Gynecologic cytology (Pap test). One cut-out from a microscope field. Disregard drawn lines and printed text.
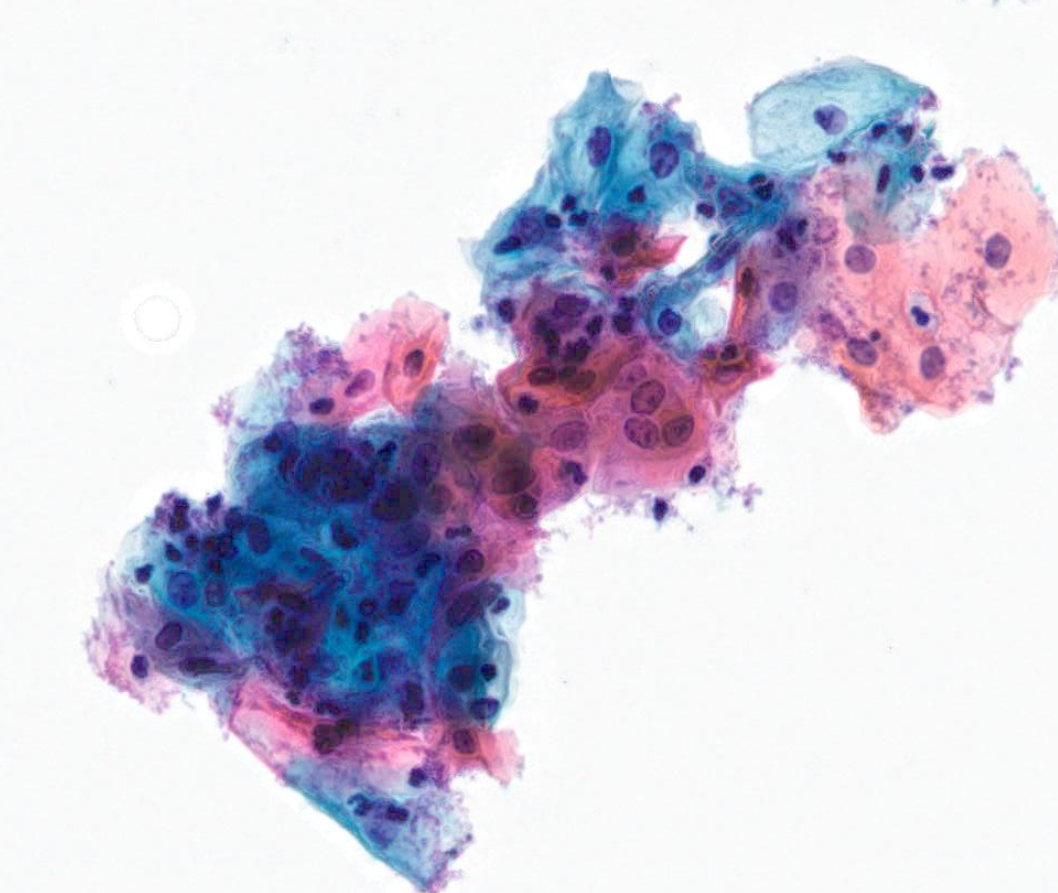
{"finding": "squamous cell(s) with repair", "category": "non-neoplastic finding"}